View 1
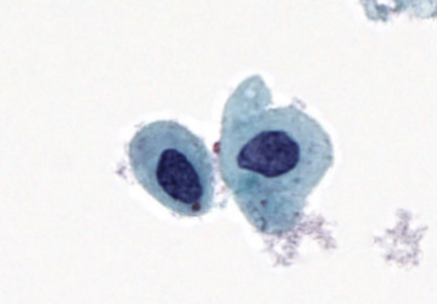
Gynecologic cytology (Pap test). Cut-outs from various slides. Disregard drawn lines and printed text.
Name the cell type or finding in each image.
HSIL.
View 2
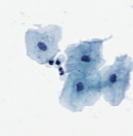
Intermediate squamous cell(s).
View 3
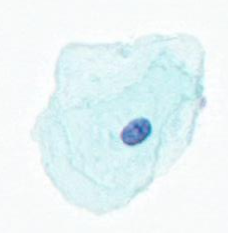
Interpretation: intermediate squamous cell(s).
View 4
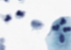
Trichomonas vaginalis.